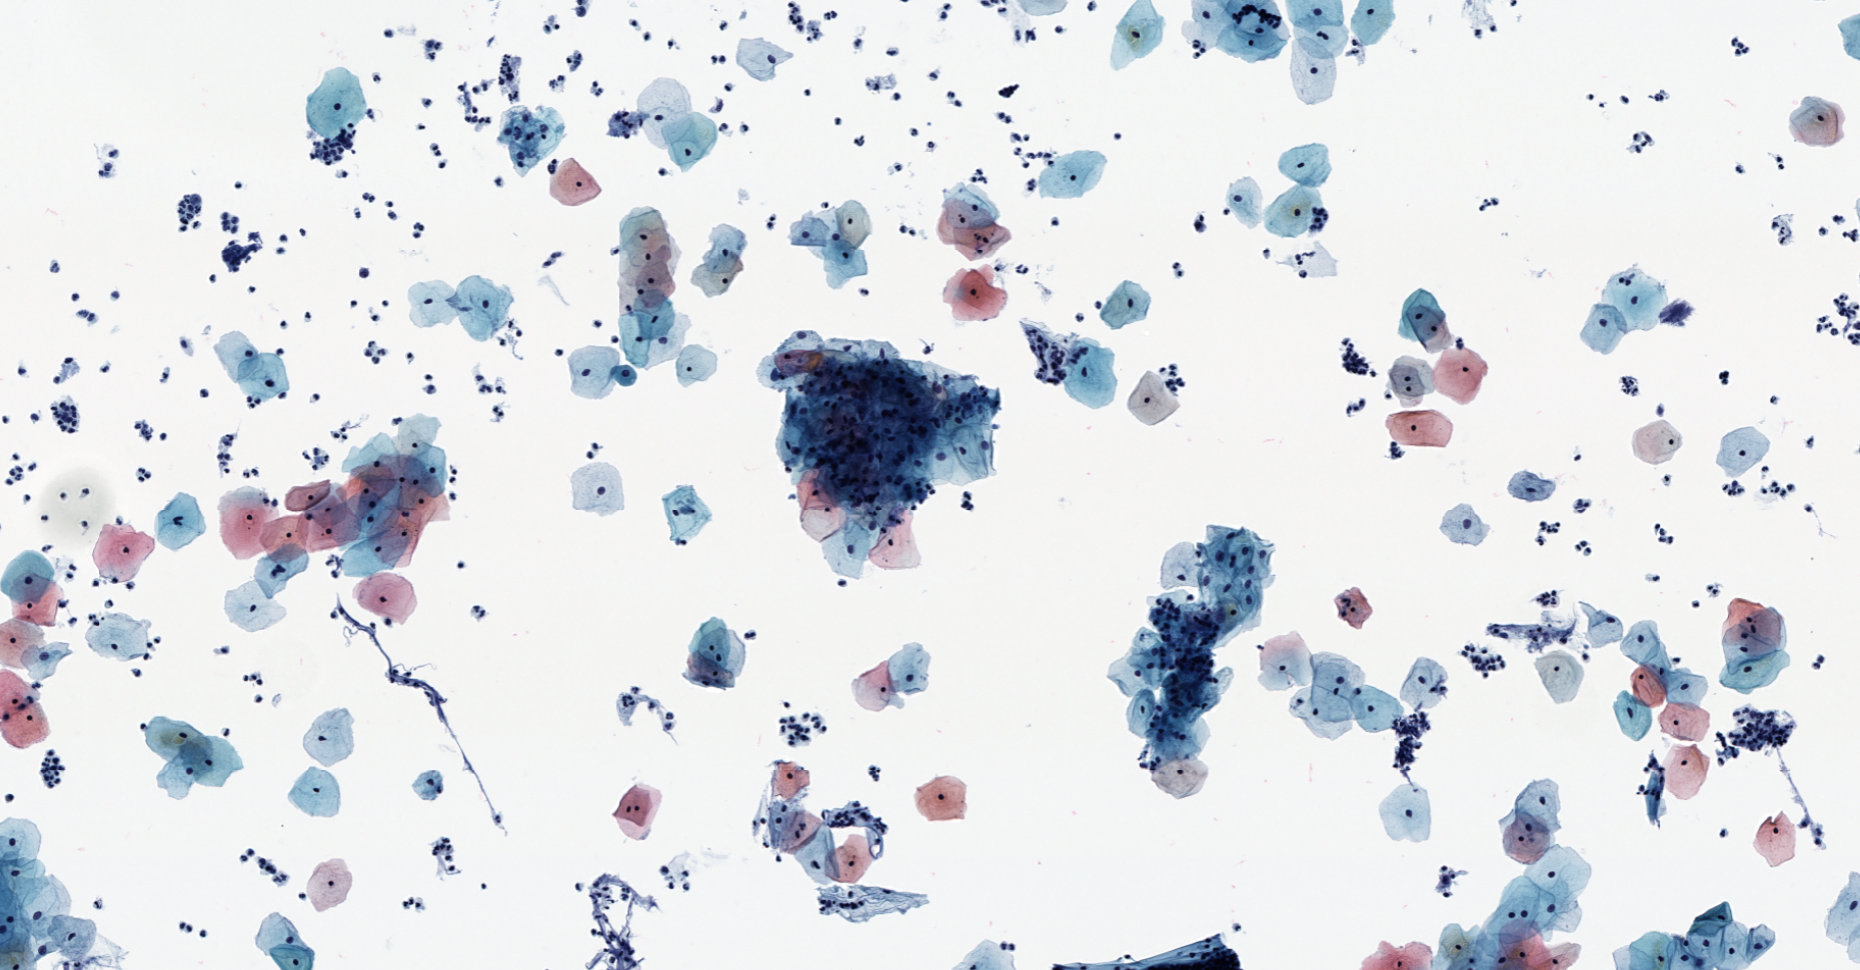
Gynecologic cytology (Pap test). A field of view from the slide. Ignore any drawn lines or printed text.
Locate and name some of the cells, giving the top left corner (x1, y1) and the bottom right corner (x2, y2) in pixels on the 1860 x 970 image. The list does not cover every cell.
- x1=1654, y1=291, x2=1698, y2=336: bacteria morphologically consistent with Actinomyces spp.